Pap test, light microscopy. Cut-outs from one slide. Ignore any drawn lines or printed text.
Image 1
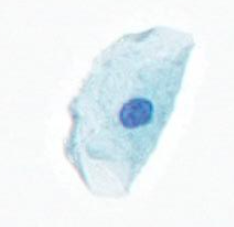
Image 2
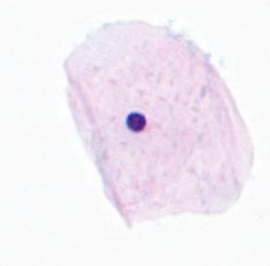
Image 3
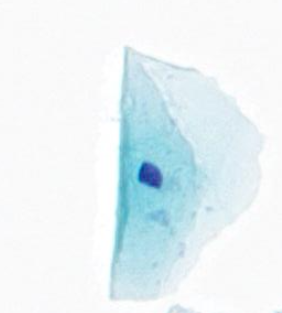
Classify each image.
Image 1: atypical squamous cells of undetermined significance (ASC-US)
Image 2: superficial squamous cell(s)
Image 3: intermediate squamous cell(s)